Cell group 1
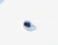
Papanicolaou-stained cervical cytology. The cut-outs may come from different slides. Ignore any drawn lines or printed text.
{"finding": "neutrophil(s)"}
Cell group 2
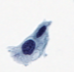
{"finding": "LSIL", "category": "epithelial cell abnormality, squamous"}
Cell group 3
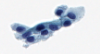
{"finding": "parabasal cell(s)", "category": "normal cellular component"}
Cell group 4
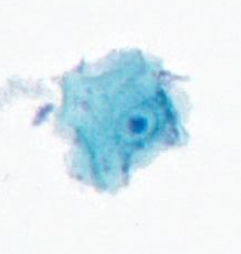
{"finding": "superficial squamous cell(s)", "category": "normal cellular component"}
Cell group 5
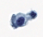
{"finding": "ASC-H", "category": "epithelial cell abnormality, squamous"}
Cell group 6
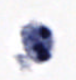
{"finding": "neutrophil(s)"}